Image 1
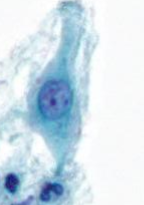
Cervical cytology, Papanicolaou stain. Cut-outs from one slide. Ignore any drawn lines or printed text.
Finding: squamous metaplasia
Category: non-neoplastic finding
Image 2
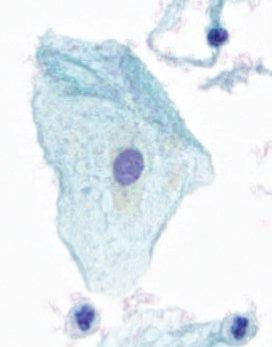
Finding: intermediate squamous cell(s)
Category: normal cellular component
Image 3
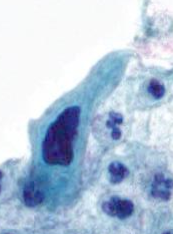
Finding: squamous cell carcinoma (SCC)
Category: epithelial cell abnormality, squamous
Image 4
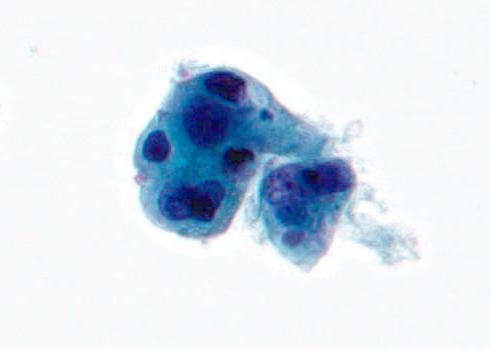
Finding: HSIL
Category: epithelial cell abnormality, squamous
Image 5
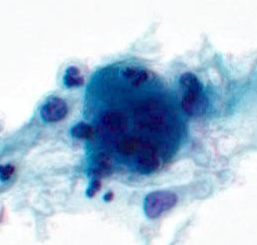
Finding: atypical squamous cells, cannot exclude HSIL (ASC-H)
Category: epithelial cell abnormality, squamous